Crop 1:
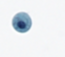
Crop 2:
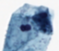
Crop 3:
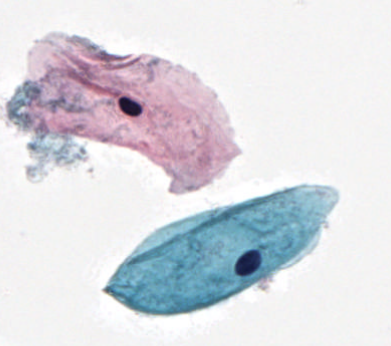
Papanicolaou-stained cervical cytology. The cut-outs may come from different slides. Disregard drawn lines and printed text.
Crop 1: parabasal cell(s)
Crop 2: intermediate squamous cell(s)
Crop 3: superficial squamous cell(s)